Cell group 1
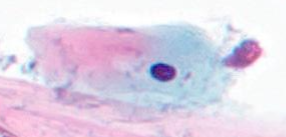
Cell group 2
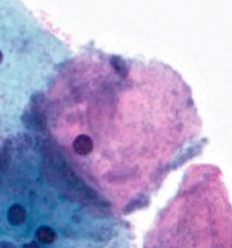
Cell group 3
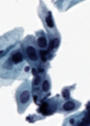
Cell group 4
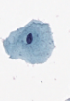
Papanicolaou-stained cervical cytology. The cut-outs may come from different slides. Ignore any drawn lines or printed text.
Cell group 1: ASC-US
Cell group 2: superficial squamous cell(s)
Cell group 3: atypical squamous cells, cannot exclude HSIL (ASC-H)
Cell group 4: intermediate squamous cell(s)